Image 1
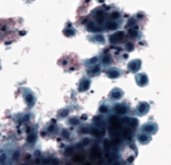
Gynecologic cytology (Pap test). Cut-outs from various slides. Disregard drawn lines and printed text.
Finding: squamous metaplasia
Category: non-neoplastic finding
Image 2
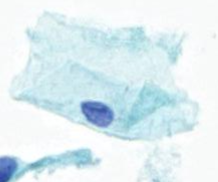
Finding: intermediate squamous cell(s)
Category: normal cellular component
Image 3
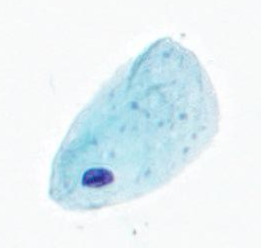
Finding: intermediate squamous cell(s)
Category: normal cellular component
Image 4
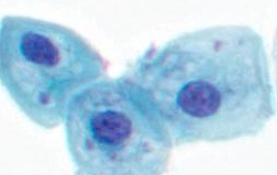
Finding: squamous metaplasia
Category: non-neoplastic finding
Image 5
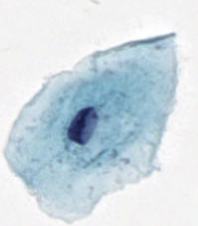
Finding: intermediate squamous cell(s)
Category: normal cellular component
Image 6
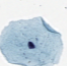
Finding: superficial squamous cell(s)
Category: normal cellular component
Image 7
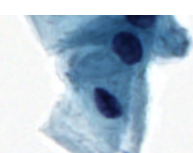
Finding: superficial squamous cell(s)
Category: normal cellular component
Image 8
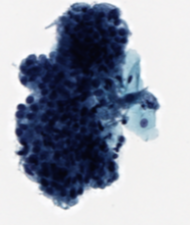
Finding: endocervical glandular cell(s)
Category: normal cellular component